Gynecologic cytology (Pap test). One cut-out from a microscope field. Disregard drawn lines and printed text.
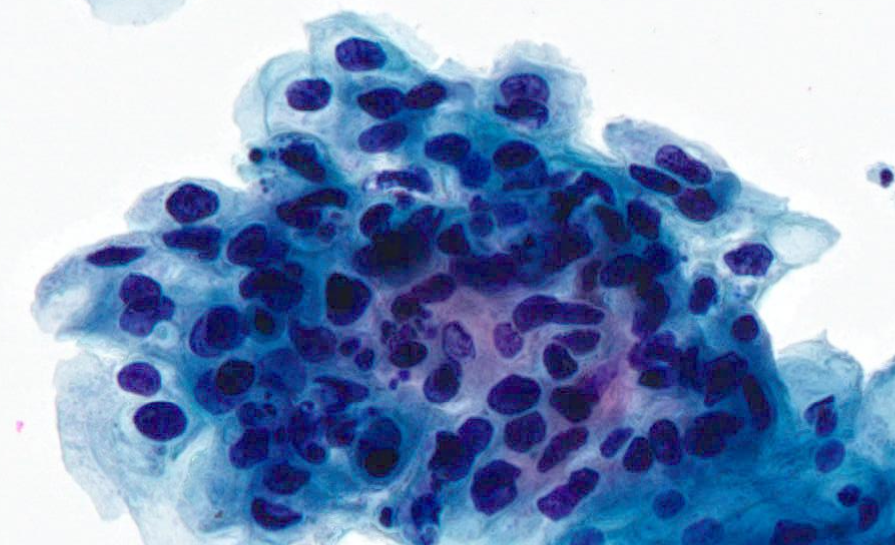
Read as HSIL.